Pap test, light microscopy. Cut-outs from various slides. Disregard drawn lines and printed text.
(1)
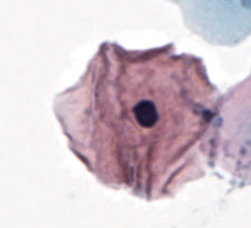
Seen here: superficial squamous cell(s) (category: normal cellular component).
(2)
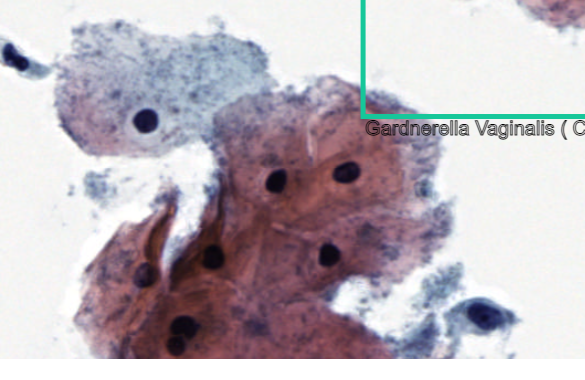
This shows shift in flora suggestive of bacterial vaginosis.
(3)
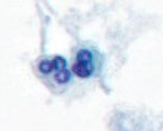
The finding here is polymorphonuclear neutrophil(s).